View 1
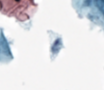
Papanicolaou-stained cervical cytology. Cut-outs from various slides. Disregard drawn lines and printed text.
The finding here is Trichomonas vaginalis.
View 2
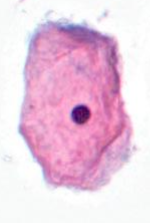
Superficial squamous cell(s).
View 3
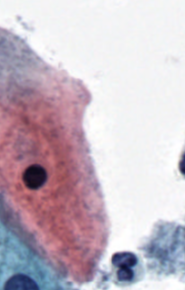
Read as superficial squamous cell(s).
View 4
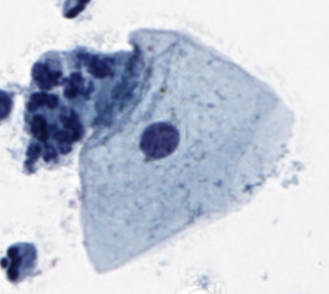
This shows intermediate squamous cell(s).
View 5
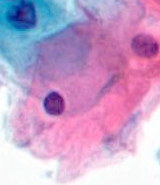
Seen here: superficial squamous cell(s) (category: normal cellular component).
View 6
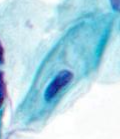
Interpretation: atypical squamous cells of undetermined significance (ASC-US).